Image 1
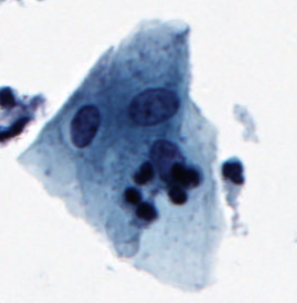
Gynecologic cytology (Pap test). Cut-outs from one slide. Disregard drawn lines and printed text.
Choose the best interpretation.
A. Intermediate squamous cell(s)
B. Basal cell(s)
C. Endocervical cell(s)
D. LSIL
A. Intermediate squamous cell(s)
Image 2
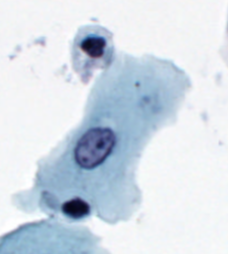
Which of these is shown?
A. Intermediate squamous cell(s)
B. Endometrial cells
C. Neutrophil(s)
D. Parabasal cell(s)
A. Intermediate squamous cell(s)
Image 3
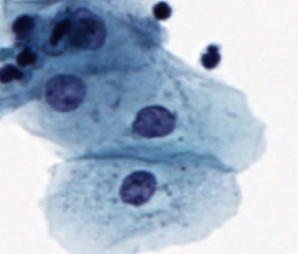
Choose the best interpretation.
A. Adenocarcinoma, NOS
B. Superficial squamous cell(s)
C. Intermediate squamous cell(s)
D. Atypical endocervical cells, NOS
C. Intermediate squamous cell(s)